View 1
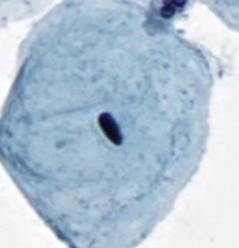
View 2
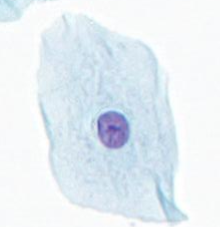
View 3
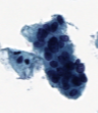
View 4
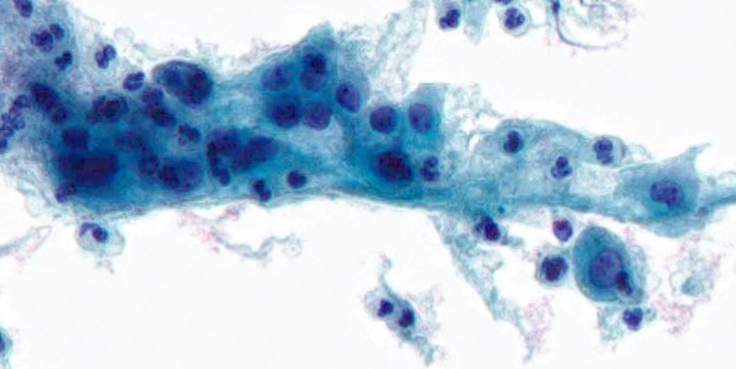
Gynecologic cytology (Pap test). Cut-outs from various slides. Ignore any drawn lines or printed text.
View 1: superficial squamous cell(s)
View 2: intermediate squamous cell(s)
View 3: atypical squamous cells, cannot exclude HSIL (ASC-H)
View 4: atypical squamous cells, cannot exclude HSIL (ASC-H)